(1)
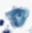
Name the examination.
Cervical Pap test under the microscope.
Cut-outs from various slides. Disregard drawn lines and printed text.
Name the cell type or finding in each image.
The finding here is squamous cell(s) with a perinuclear halo.
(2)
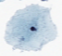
Superficial squamous cell(s). Category: normal cellular component.
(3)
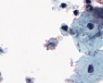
Interpretation: Trichomonas vaginalis.
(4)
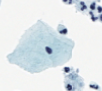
Intermediate squamous cell(s). Category: normal cellular component.
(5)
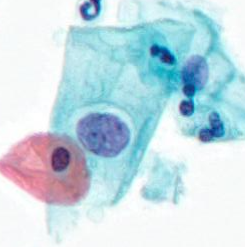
Read as squamous cell(s) with repair.
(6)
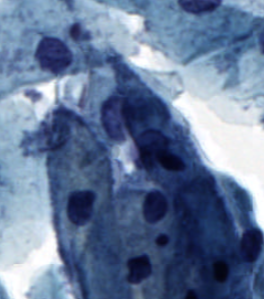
Candida spp. Category: organism.